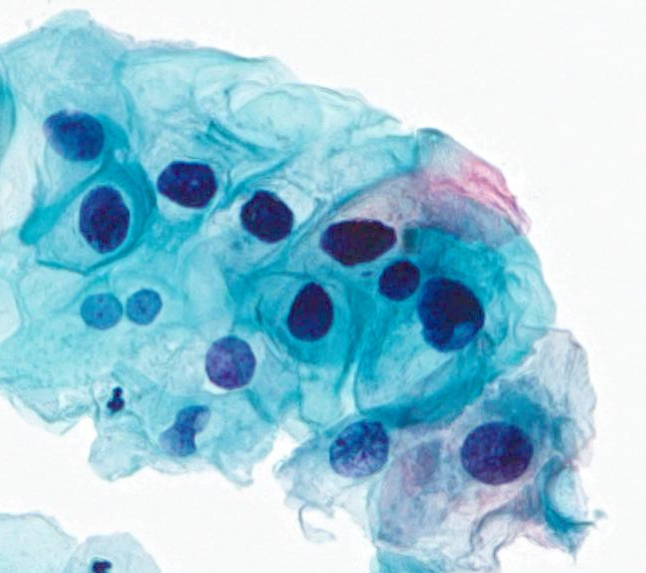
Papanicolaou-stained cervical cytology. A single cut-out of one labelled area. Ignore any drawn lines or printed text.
Interpretation: low-grade squamous intraepithelial lesion (LSIL).